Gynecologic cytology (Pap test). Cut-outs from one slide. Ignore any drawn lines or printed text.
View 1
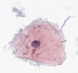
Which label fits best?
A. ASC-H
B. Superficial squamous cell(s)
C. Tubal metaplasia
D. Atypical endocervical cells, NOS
B. Superficial squamous cell(s)
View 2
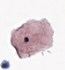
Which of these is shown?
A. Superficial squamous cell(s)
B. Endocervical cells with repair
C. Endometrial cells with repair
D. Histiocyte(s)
A. Superficial squamous cell(s)